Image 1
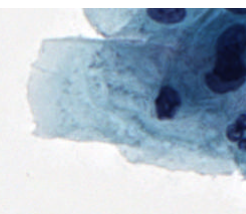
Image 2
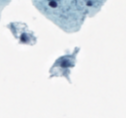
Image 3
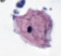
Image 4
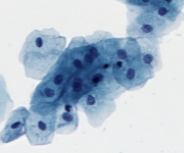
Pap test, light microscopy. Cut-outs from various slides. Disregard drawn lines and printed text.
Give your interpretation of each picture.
Image 1: intermediate squamous cell(s)
Image 2: Trichomonas vaginalis
Image 3: superficial squamous cell(s)
Image 4: intermediate squamous cell(s)